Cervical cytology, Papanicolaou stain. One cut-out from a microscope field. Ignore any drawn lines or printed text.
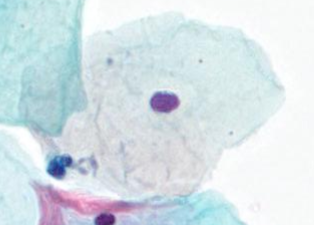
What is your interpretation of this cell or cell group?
The finding here is superficial squamous cell(s).